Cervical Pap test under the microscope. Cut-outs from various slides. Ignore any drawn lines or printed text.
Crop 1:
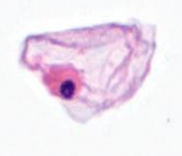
This shows superficial squamous cell(s).
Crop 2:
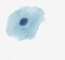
Intermediate squamous cell(s).